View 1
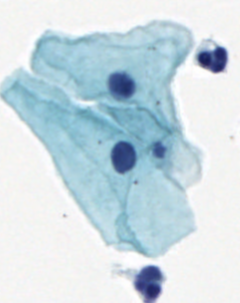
Papanicolaou-stained cervical cytology.
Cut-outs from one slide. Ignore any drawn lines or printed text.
Intermediate squamous cell(s).
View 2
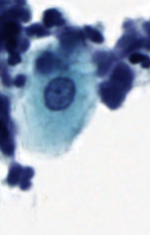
The finding here is intermediate squamous cell(s).
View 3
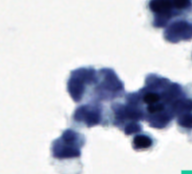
Interpretation: polymorphonuclear neutrophil(s).
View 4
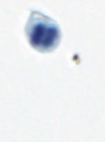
Read as polymorphonuclear neutrophil(s).
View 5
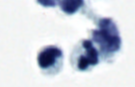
Read as polymorphonuclear neutrophil(s).